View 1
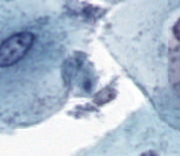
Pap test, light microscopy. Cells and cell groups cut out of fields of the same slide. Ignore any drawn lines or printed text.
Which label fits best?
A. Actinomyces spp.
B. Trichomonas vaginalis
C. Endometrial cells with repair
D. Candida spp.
B. Trichomonas vaginalis
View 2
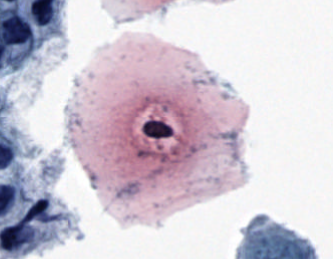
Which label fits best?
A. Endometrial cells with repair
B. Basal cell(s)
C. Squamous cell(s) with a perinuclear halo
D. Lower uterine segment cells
C. Squamous cell(s) with a perinuclear halo
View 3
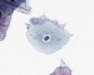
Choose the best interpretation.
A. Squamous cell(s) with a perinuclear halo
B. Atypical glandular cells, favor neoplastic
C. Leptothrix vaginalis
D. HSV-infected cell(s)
A. Squamous cell(s) with a perinuclear halo